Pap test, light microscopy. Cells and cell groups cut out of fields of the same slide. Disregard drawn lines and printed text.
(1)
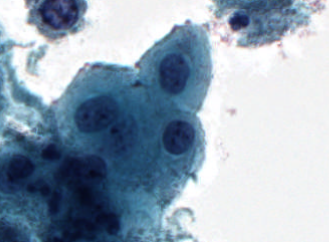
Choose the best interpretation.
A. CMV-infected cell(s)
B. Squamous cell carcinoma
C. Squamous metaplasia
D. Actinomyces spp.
C. Squamous metaplasia
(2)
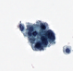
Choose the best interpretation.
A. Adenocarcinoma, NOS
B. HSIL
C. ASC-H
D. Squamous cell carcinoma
B. HSIL
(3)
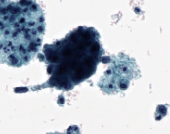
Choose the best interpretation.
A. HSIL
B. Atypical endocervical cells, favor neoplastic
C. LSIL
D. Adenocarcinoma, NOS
A. HSIL